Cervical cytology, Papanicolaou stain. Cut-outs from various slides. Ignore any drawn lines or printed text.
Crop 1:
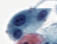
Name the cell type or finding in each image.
Squamous metaplasia. Category: non-neoplastic finding.
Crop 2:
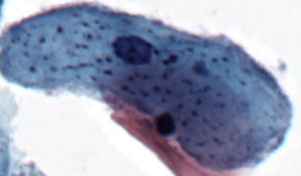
The finding here is intermediate squamous cell(s).
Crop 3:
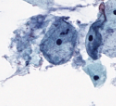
Shift in flora suggestive of bacterial vaginosis.
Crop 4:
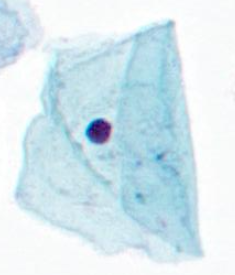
Interpretation: superficial squamous cell(s).